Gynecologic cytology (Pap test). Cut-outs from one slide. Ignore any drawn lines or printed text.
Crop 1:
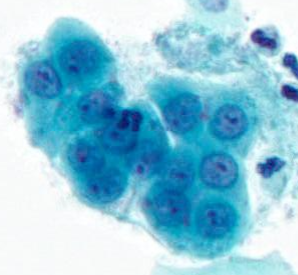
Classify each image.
Endocervical cells with repair.
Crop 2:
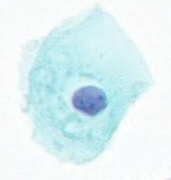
The finding here is intermediate squamous cell(s).
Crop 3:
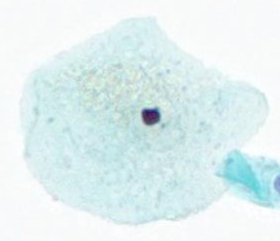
Read as superficial squamous cell(s).
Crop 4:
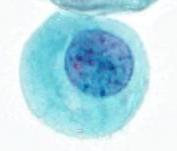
ASC-H.